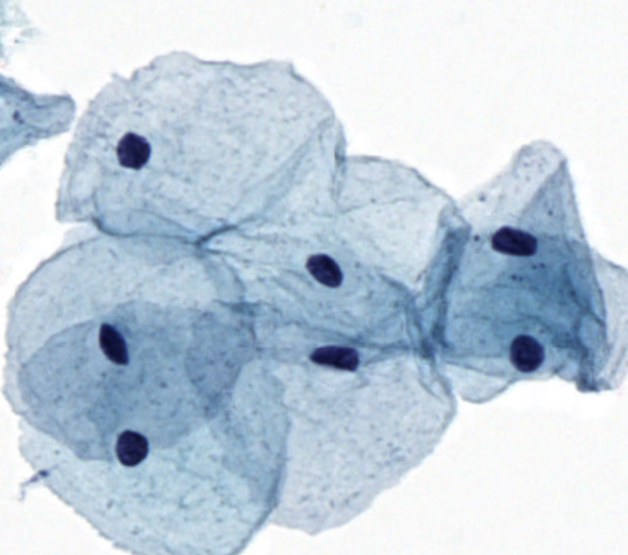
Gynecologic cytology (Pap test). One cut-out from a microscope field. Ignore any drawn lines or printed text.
Finding: intermediate squamous cell(s)
Category: normal cellular component